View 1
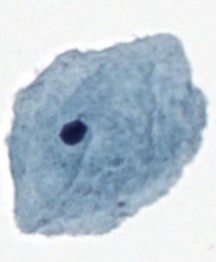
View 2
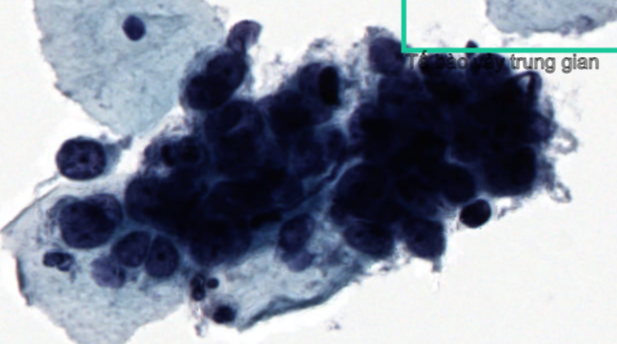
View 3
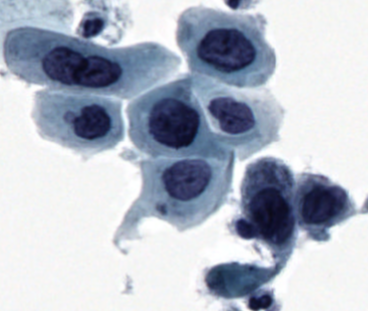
Cervical cytology, Papanicolaou stain.
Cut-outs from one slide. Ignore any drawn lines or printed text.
View 1: intermediate squamous cell(s)
View 2: HSIL
View 3: ASC-H